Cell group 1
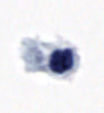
Pap test, light microscopy.
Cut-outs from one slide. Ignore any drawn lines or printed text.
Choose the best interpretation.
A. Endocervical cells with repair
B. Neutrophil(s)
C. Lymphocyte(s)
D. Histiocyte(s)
B. Neutrophil(s)
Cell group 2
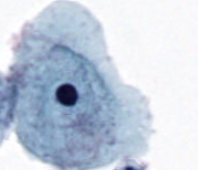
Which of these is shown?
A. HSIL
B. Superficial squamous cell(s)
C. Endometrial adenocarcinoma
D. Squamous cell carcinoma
B. Superficial squamous cell(s)